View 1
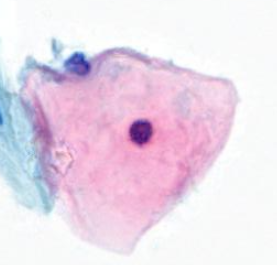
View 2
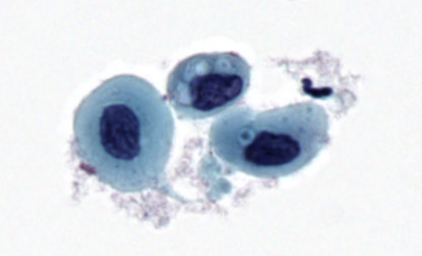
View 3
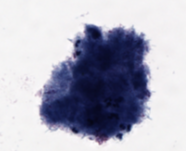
Papanicolaou-stained cervical cytology.
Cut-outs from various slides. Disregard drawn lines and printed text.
View 1: superficial squamous cell(s)
View 2: HSIL
View 3: bacteria morphologically consistent with Actinomyces spp.